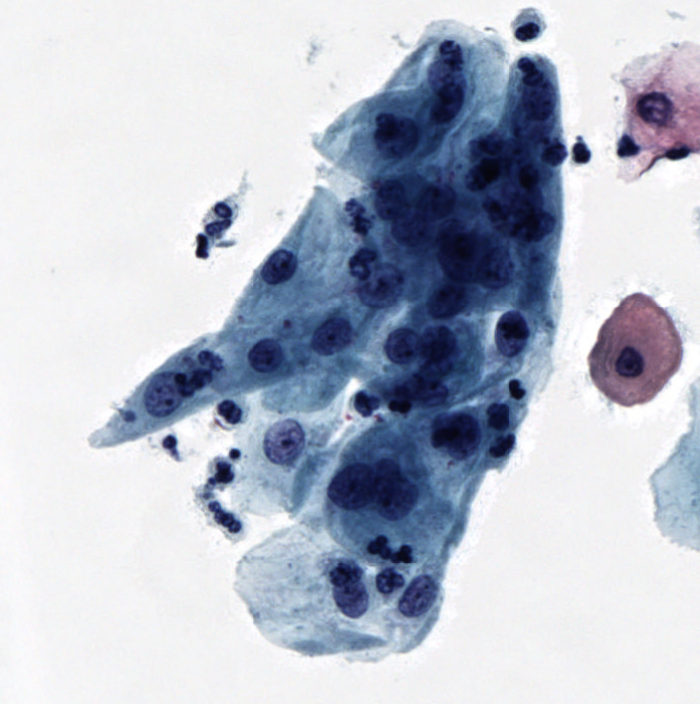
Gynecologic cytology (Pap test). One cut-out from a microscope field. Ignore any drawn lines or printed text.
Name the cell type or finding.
Squamous metaplasia. Category: non-neoplastic finding.